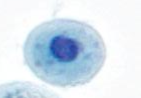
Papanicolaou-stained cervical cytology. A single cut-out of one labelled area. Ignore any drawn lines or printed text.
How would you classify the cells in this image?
This shows parabasal cell(s).